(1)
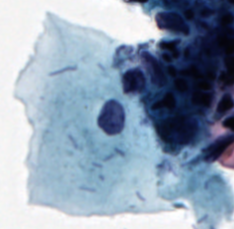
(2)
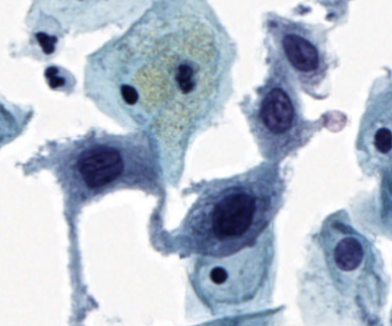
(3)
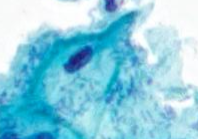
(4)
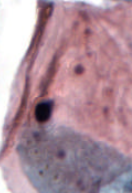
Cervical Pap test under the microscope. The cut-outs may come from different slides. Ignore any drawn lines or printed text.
Image 1: intermediate squamous cell(s)
Image 2: squamous metaplasia
Image 3: superficial squamous cell(s)
Image 4: superficial squamous cell(s)